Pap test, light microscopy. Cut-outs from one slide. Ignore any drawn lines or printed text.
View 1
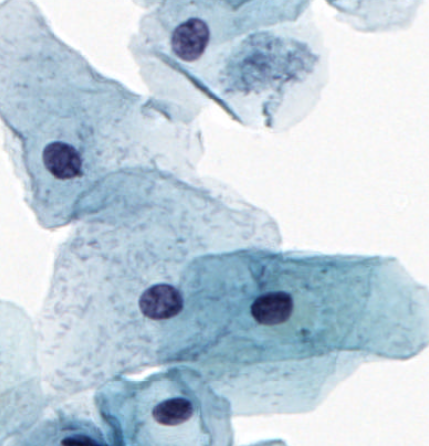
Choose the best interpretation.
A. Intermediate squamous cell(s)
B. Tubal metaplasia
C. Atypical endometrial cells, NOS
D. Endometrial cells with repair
A. Intermediate squamous cell(s)
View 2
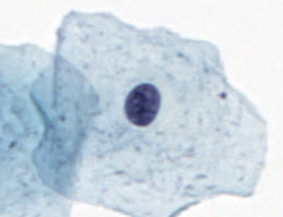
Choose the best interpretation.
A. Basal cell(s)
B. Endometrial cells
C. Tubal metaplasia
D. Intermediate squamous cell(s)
D. Intermediate squamous cell(s)